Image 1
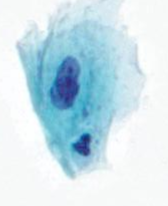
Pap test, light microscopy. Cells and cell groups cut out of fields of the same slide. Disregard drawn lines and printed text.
Intermediate squamous cell(s). Category: normal cellular component.
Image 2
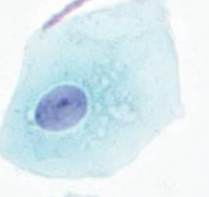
Interpretation: intermediate squamous cell(s).
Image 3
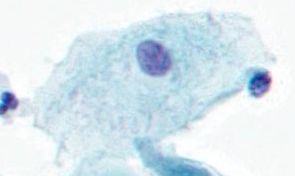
Interpretation: intermediate squamous cell(s).
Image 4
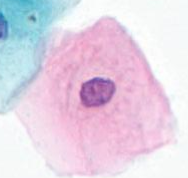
The finding here is keratotic change.
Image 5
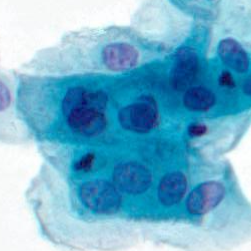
Interpretation: squamous metaplasia.
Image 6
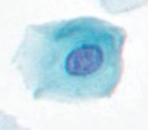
Seen here: squamous metaplasia (category: non-neoplastic finding).